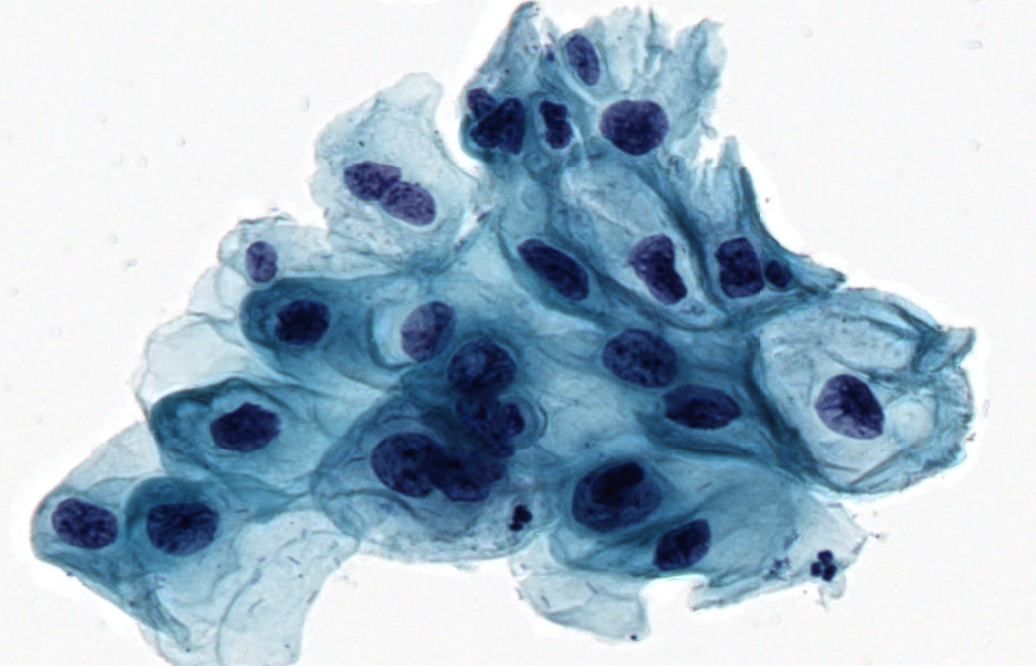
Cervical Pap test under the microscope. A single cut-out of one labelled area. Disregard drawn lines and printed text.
{"finding": "LSIL", "category": "epithelial cell abnormality, squamous"}